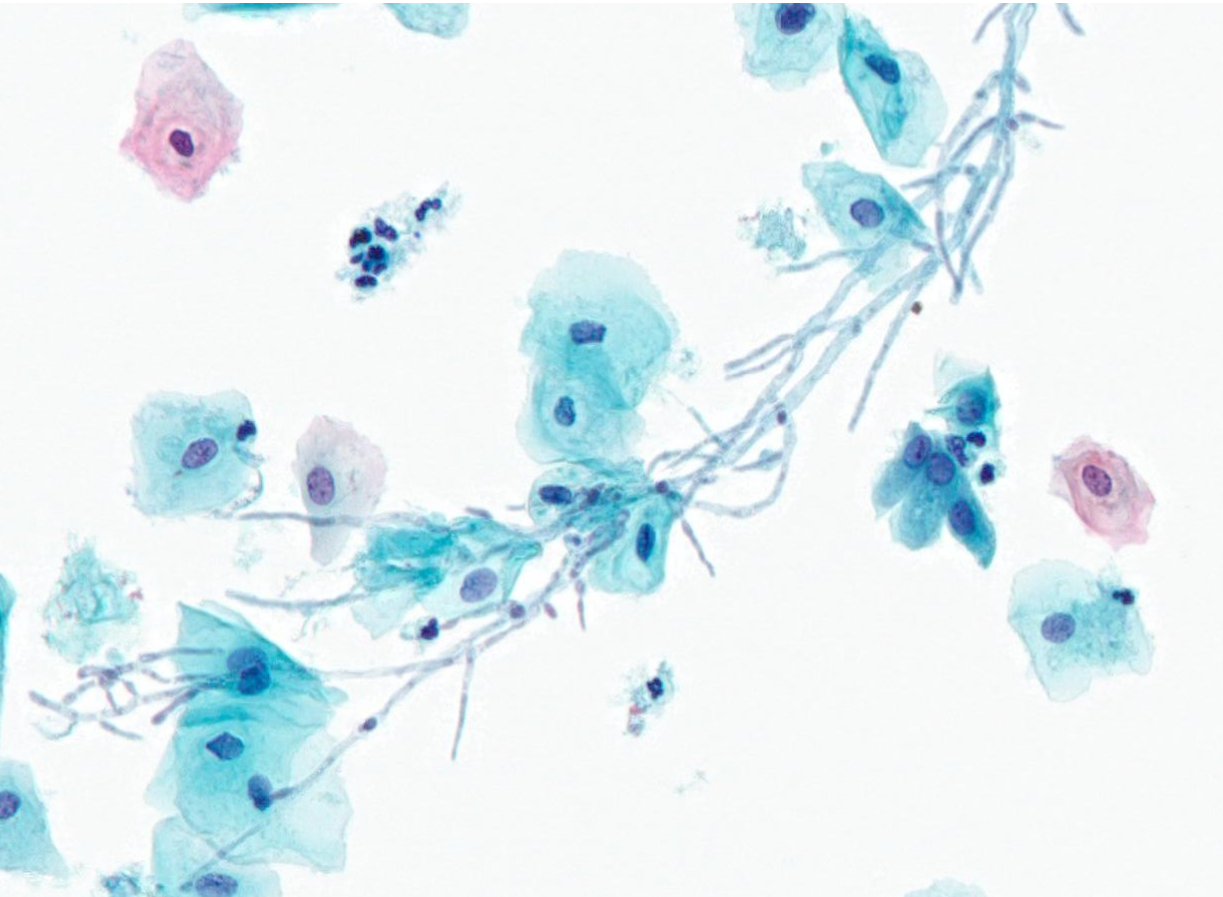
Cervical cytology, Papanicolaou stain.
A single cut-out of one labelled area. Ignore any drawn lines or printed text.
Read as Candida spp.